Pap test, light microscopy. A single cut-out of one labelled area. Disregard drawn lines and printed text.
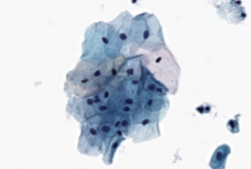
{"finding": "intermediate squamous cell(s)", "category": "normal cellular component"}